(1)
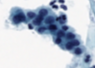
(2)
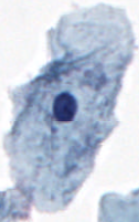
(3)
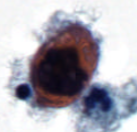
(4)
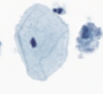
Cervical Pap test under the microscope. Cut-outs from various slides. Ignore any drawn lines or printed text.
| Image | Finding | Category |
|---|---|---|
| 1 | endocervical cells with repair | non-neoplastic finding |
| 2 | superficial squamous cell(s) | normal cellular component |
| 3 | high-grade squamous intraepithelial lesion (HSIL) | epithelial cell abnormality, squamous |
| 4 | superficial squamous cell(s) | normal cellular component |